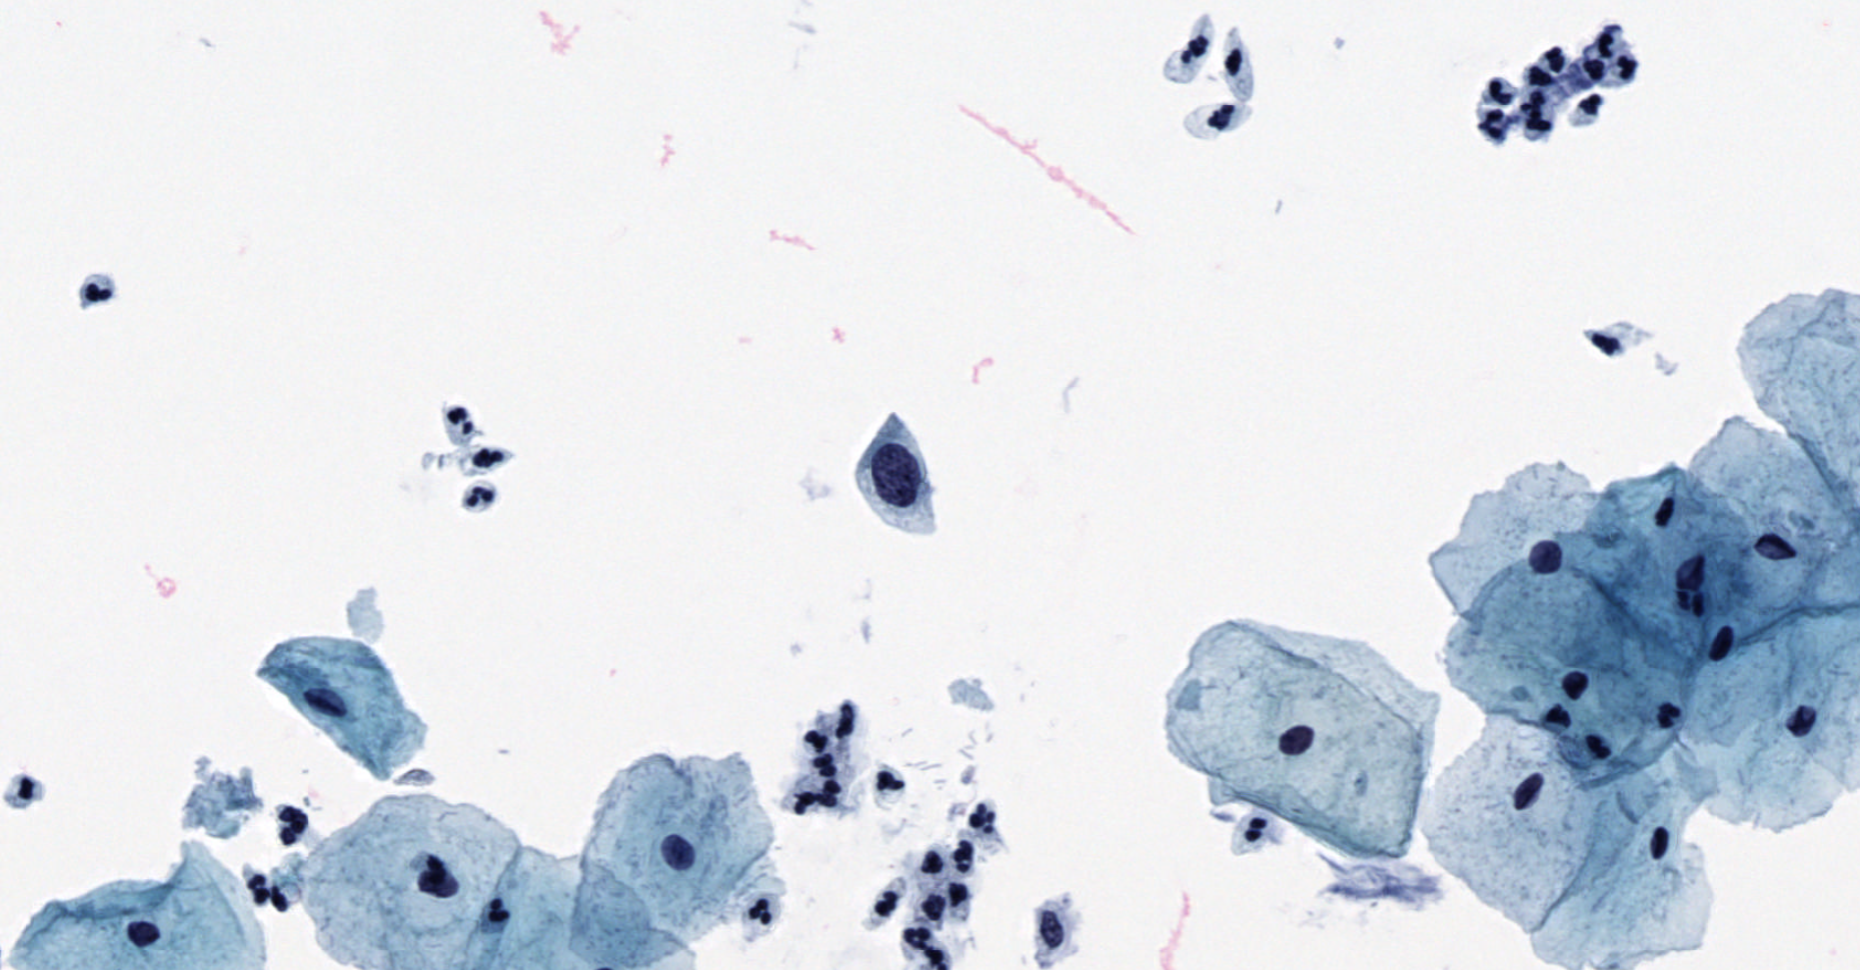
Cervical cytology, Papanicolaou stain.
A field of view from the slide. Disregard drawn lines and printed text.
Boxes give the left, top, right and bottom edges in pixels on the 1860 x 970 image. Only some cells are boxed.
- left=164, top=681, right=553, bottom=970: intermediate squamous cell(s)
- left=557, top=716, right=824, bottom=970: intermediate squamous cell(s)
- left=756, top=366, right=992, bottom=571: ASC-H
- left=1121, top=598, right=1429, bottom=851: intermediate squamous cell(s)
- left=1412, top=442, right=1860, bottom=810: intermediate squamous cell(s)